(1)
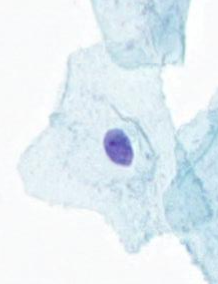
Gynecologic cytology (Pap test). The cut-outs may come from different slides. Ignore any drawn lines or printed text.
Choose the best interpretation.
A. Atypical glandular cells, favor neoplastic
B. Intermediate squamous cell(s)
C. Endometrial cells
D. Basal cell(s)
B. Intermediate squamous cell(s)
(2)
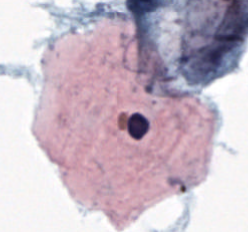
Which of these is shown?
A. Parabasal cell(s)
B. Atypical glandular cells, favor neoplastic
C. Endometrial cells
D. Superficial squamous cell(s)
D. Superficial squamous cell(s)
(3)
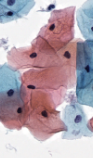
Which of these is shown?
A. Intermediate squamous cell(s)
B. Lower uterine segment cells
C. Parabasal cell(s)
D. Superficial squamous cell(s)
D. Superficial squamous cell(s)